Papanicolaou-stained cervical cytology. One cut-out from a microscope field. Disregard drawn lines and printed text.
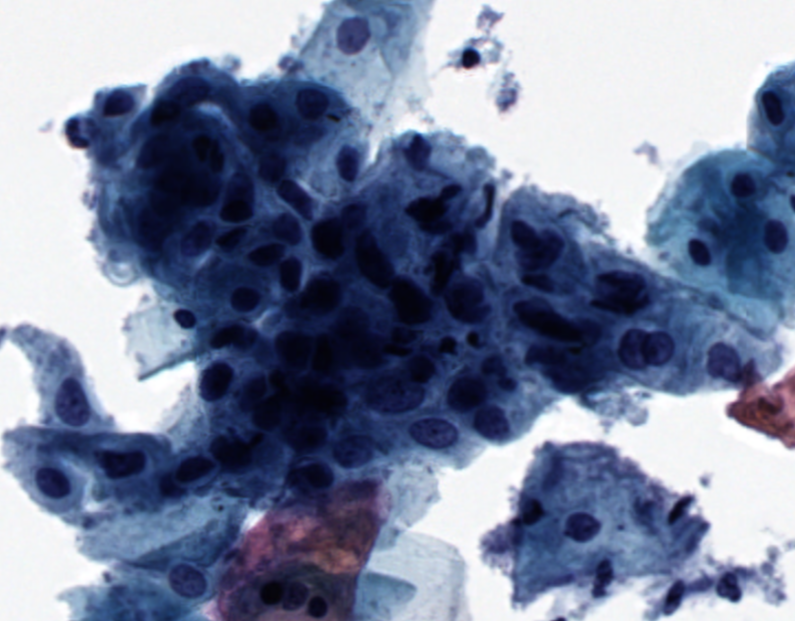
The finding here is low-grade squamous intraepithelial lesion (LSIL).